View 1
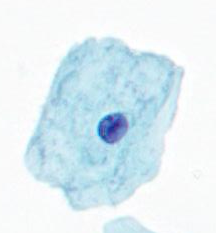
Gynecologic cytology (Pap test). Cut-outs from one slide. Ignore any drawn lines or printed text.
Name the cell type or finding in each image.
This shows intermediate squamous cell(s).
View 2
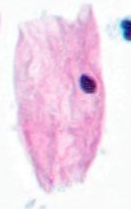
Seen here: superficial squamous cell(s) (category: normal cellular component).
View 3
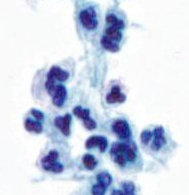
Read as neutrophil(s).
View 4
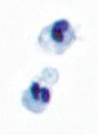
Read as neutrophil(s).
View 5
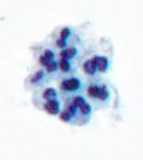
Neutrophil(s).
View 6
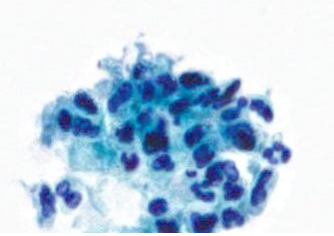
Neutrophil(s).